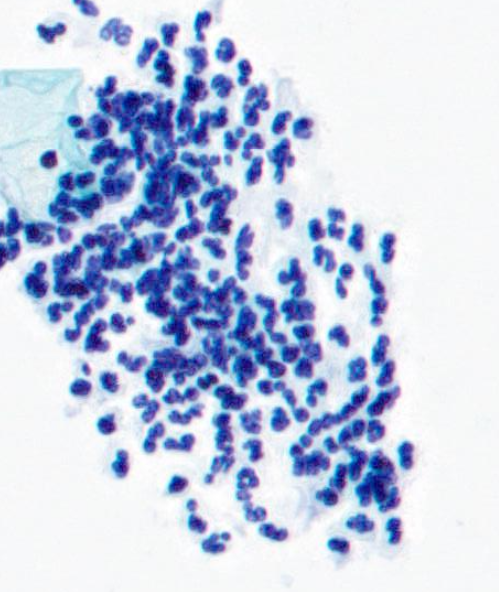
Pap test, light microscopy.
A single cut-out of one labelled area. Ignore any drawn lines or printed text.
Polymorphonuclear neutrophil(s).